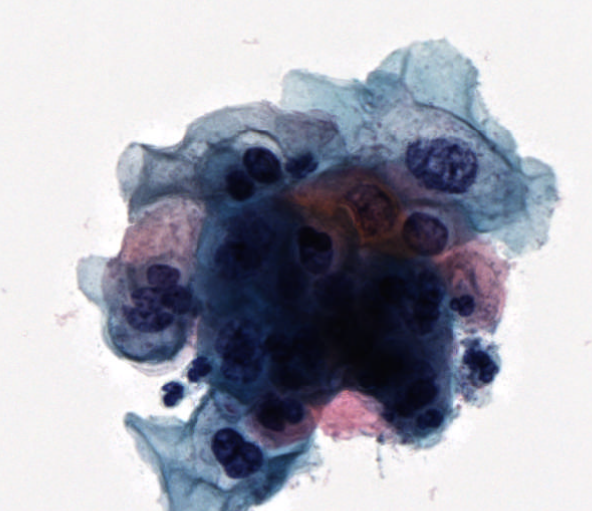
Pap test, light microscopy.
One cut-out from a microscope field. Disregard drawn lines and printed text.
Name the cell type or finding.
LSIL.